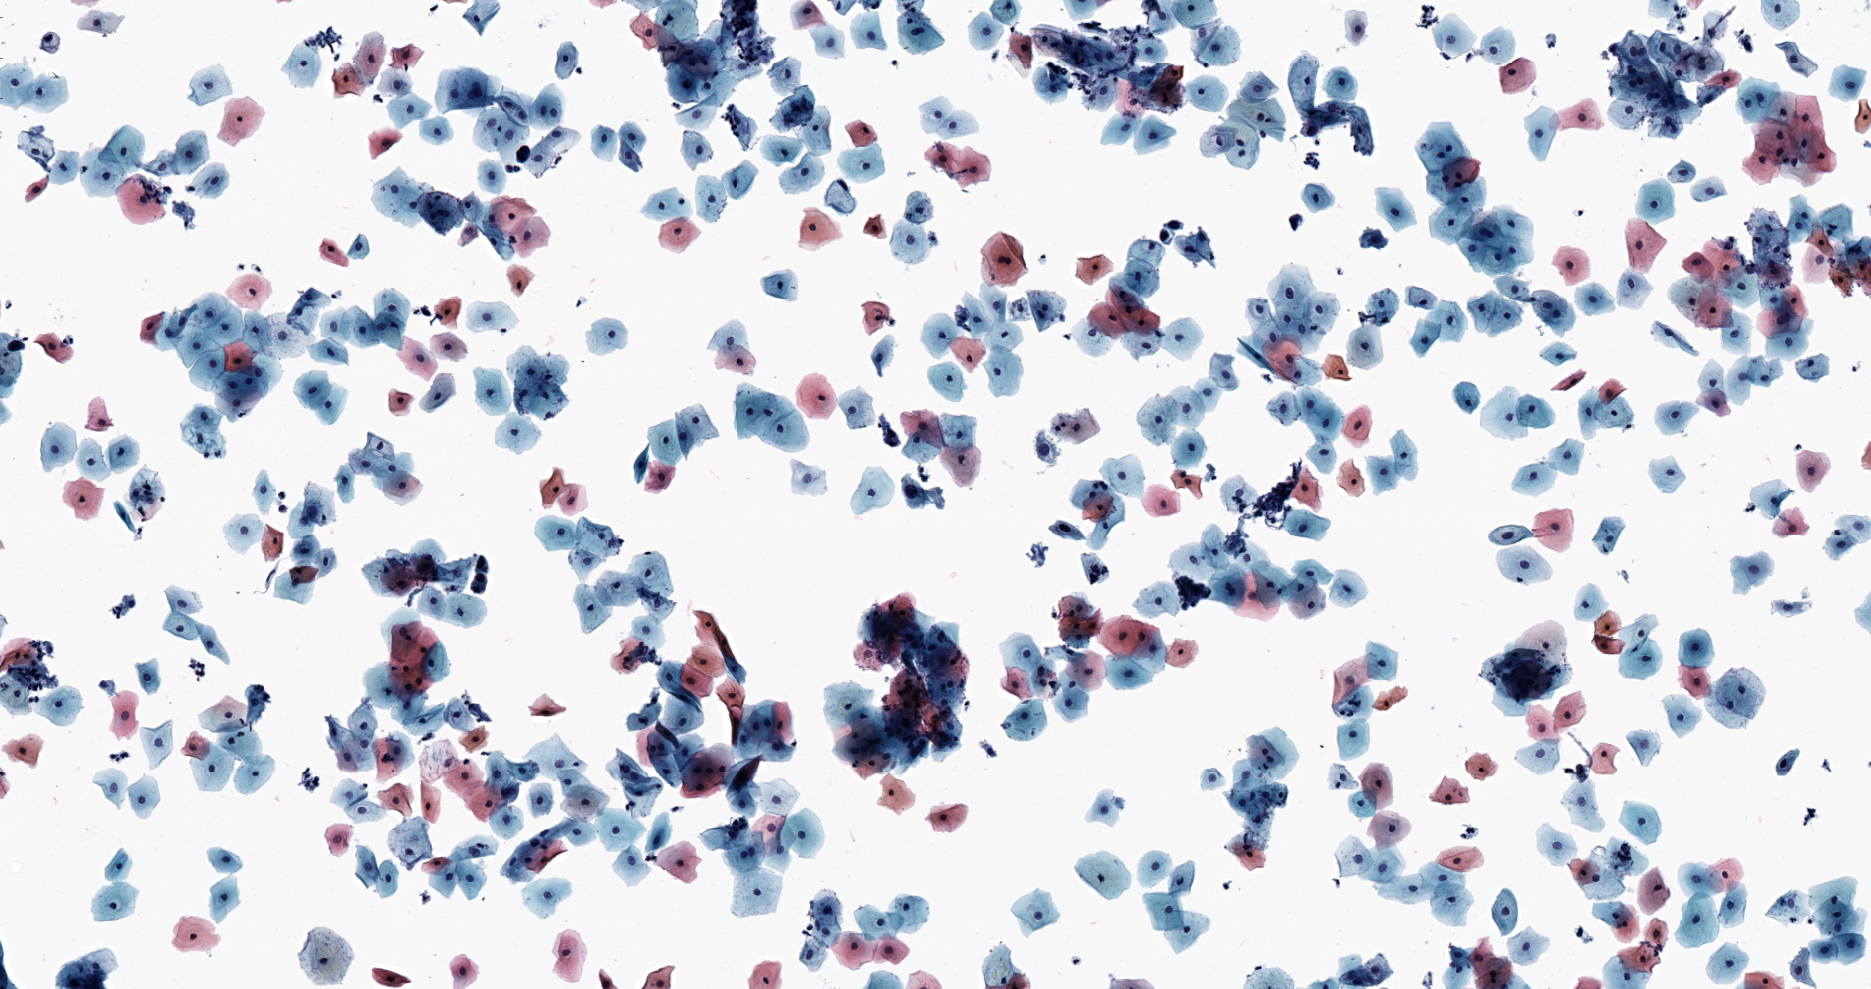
Cervical Pap test under the microscope.
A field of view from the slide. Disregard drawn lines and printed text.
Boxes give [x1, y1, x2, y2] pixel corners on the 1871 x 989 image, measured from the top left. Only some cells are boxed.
HSIL at [1030, 412, 1067, 472]